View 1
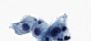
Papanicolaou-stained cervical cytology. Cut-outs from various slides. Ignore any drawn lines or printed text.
Interpretation: low-grade squamous intraepithelial lesion (LSIL).
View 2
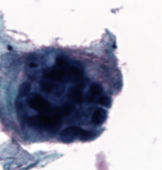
Seen here: adenocarcinoma, NOS (category: epithelial cell abnormality, glandular).
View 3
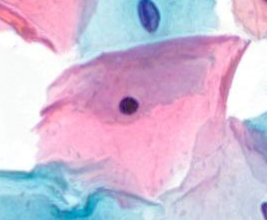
Read as superficial squamous cell(s).
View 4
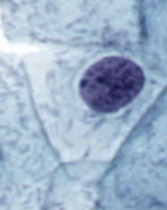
This shows atypical squamous cells of undetermined significance (ASC-US).
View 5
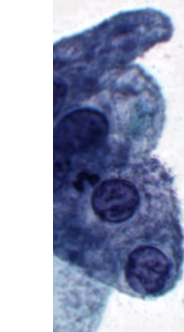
Low-grade squamous intraepithelial lesion (LSIL). Category: epithelial cell abnormality, squamous.